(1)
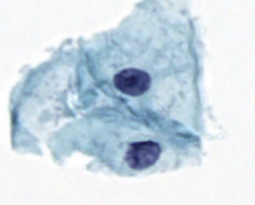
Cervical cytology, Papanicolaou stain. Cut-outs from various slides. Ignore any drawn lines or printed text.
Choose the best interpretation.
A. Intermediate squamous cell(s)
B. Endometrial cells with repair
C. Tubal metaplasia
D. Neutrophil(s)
A. Intermediate squamous cell(s)
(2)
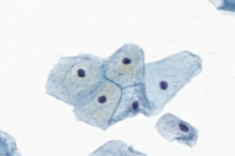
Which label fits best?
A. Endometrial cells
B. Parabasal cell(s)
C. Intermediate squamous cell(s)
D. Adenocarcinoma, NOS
C. Intermediate squamous cell(s)
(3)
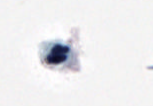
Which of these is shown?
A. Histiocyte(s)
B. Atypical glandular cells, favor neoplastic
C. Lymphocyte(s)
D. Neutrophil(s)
D. Neutrophil(s)